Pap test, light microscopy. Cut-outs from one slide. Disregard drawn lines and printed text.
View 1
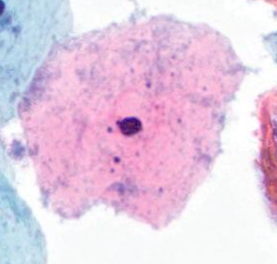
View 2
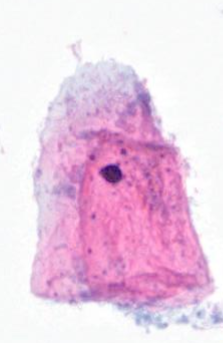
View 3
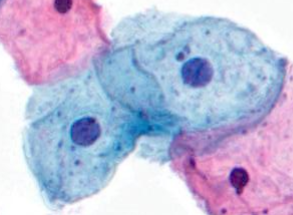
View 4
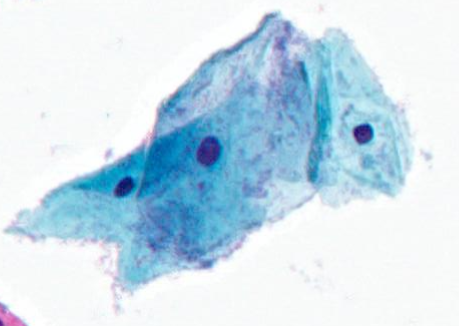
View 1: superficial squamous cell(s)
View 2: Gardnerella vaginalis (shift in flora suggestive of bacterial vaginosis)
View 3: intermediate squamous cell(s)
View 4: superficial squamous cell(s)